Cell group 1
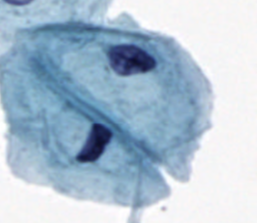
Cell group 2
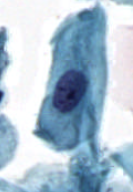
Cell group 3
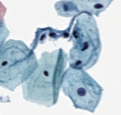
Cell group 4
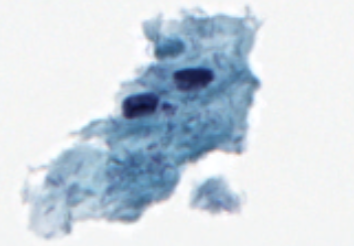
Papanicolaou-stained cervical cytology.
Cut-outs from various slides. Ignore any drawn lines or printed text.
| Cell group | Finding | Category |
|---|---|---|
| 1 | intermediate squamous cell(s) | normal cellular component |
| 2 | intermediate squamous cell(s) | normal cellular component |
| 3 | intermediate squamous cell(s) | normal cellular component |
| 4 | intermediate squamous cell(s) | normal cellular component |